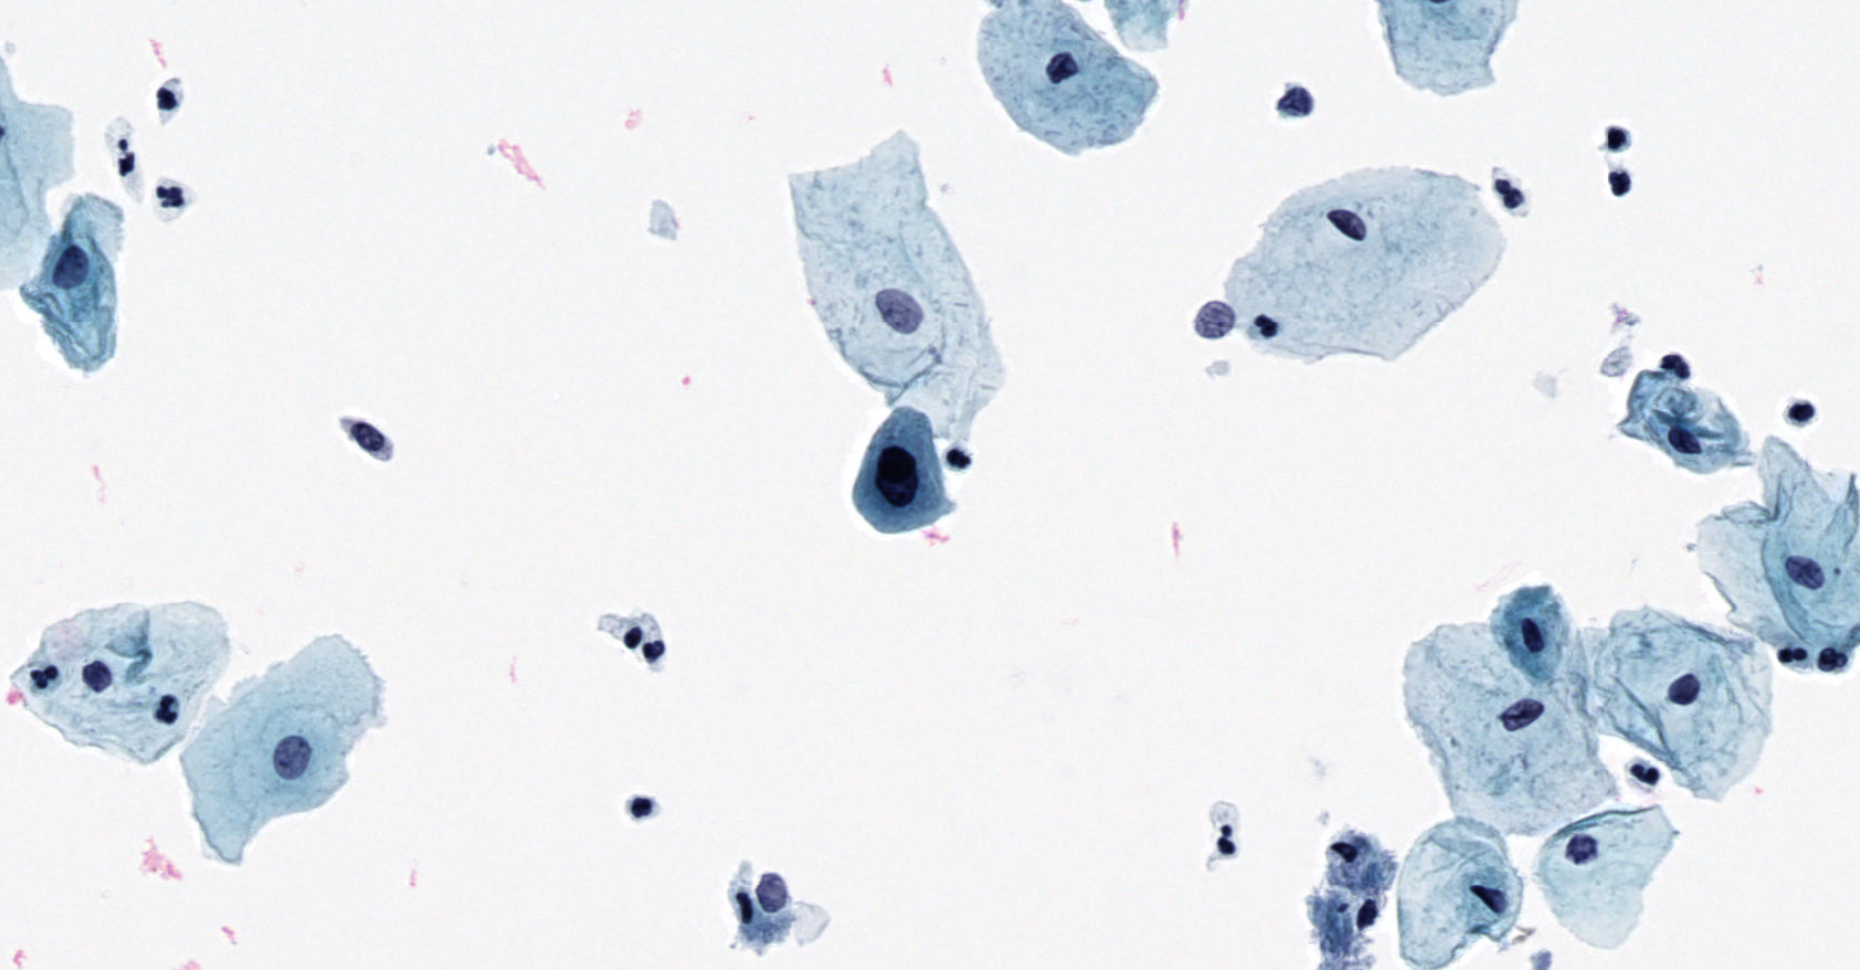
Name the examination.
Cervical Pap test under the microscope.
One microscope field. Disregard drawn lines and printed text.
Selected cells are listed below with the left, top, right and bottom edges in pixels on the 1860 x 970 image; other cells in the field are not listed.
- left=0, top=169, right=183, bottom=449: intermediate squamous cell(s)
- left=0, top=523, right=481, bottom=893: intermediate squamous cell(s)
- left=813, top=377, right=1040, bottom=563: atypical squamous cells, cannot exclude HSIL (ASC-H)
- left=1200, top=88, right=1580, bottom=438: intermediate squamous cell(s)
- left=1342, top=593, right=1652, bottom=945: intermediate squamous cell(s)
- left=1619, top=333, right=1860, bottom=674: intermediate squamous cell(s)